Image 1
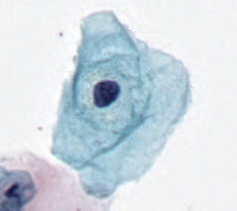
Papanicolaou-stained cervical cytology.
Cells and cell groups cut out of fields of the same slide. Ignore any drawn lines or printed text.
{"finding": "intermediate squamous cell(s)", "category": "normal cellular component"}
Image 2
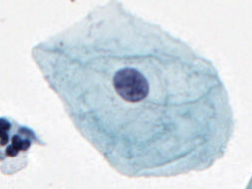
{"finding": "intermediate squamous cell(s)", "category": "normal cellular component"}
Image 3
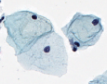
{"finding": "superficial squamous cell(s)", "category": "normal cellular component"}
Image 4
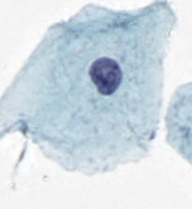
{"finding": "intermediate squamous cell(s)", "category": "normal cellular component"}